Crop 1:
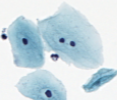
Gynecologic cytology (Pap test).
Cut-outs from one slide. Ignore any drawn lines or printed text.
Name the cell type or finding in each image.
Read as superficial squamous cell(s).
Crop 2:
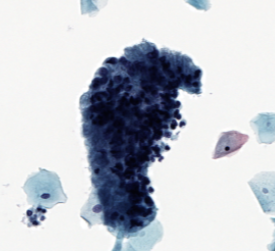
The finding here is endocervical glandular cell(s).
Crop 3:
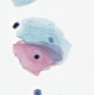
This shows superficial squamous cell(s).
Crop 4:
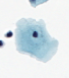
Interpretation: superficial squamous cell(s).
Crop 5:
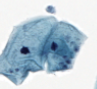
Interpretation: superficial squamous cell(s).
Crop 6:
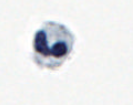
This shows neutrophil(s).